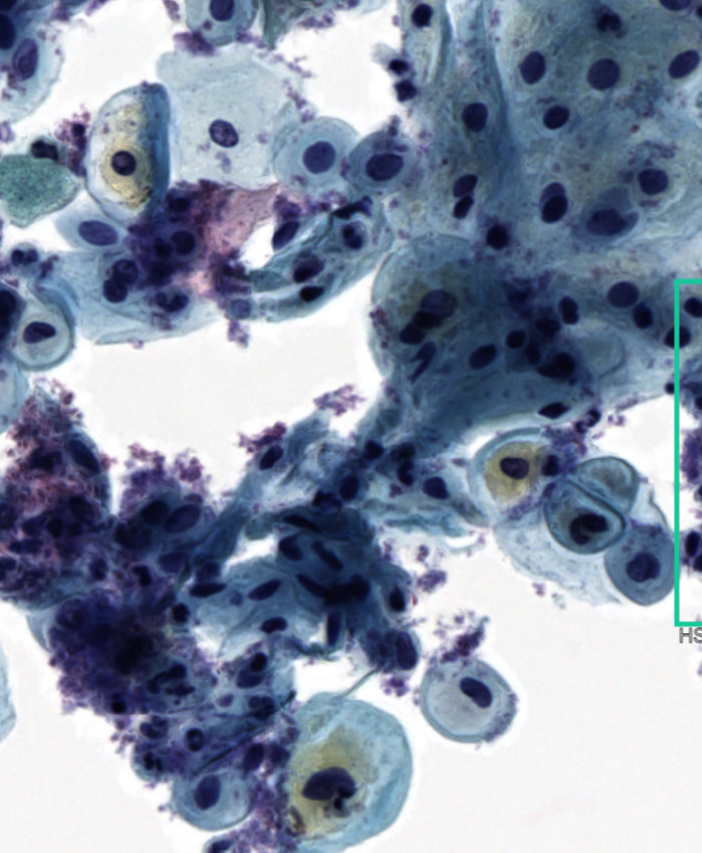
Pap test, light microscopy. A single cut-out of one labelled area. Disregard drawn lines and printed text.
Parabasal cell(s). Category: normal cellular component.